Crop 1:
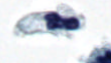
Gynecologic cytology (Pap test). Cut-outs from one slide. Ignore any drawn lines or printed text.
The finding here is neutrophil(s).
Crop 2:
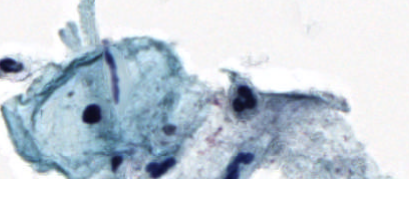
Interpretation: intermediate squamous cell(s).
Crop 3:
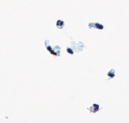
Neutrophil(s).
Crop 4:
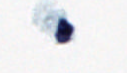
The finding here is neutrophil(s).